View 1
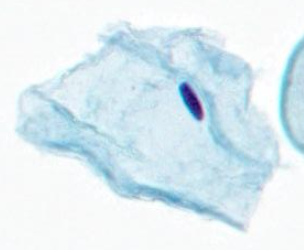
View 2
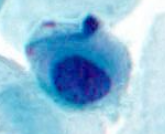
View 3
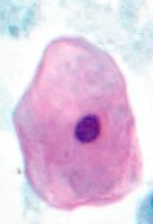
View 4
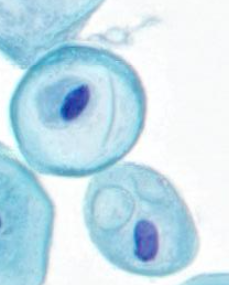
Papanicolaou-stained cervical cytology.
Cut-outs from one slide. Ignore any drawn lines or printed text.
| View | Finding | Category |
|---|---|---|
| 1 | superficial squamous cell(s) | normal cellular component |
| 2 | high-grade squamous intraepithelial lesion (HSIL) | epithelial cell abnormality, squamous |
| 3 | superficial squamous cell(s) | normal cellular component |
| 4 | intermediate squamous cell(s) | normal cellular component |